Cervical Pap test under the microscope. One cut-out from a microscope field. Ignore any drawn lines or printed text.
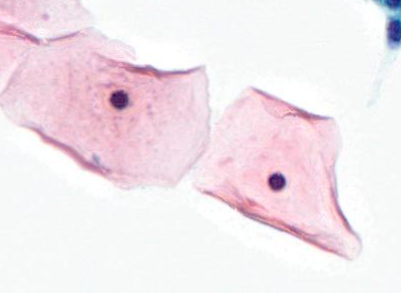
Finding: superficial squamous cell(s)
Category: normal cellular component